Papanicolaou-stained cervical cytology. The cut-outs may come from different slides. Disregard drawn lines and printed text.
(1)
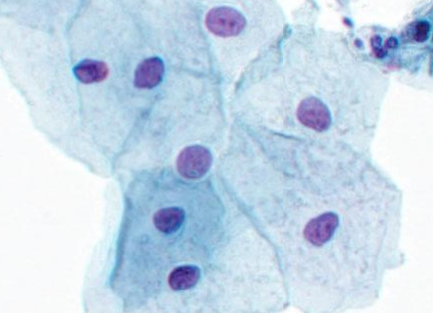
This shows intermediate squamous cell(s).
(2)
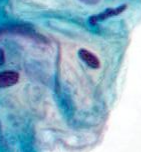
The finding here is superficial squamous cell(s).
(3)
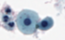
Parabasal cell(s). Category: normal cellular component.
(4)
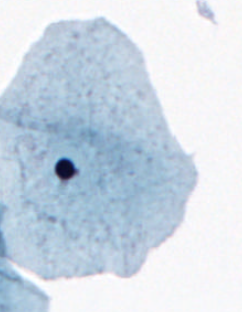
Superficial squamous cell(s).